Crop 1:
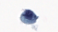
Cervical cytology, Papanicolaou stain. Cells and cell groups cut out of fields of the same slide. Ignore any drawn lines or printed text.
Atypical squamous cells, cannot exclude HSIL (ASC-H). Category: epithelial cell abnormality, squamous.
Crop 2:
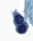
Read as high-grade squamous intraepithelial lesion (HSIL).
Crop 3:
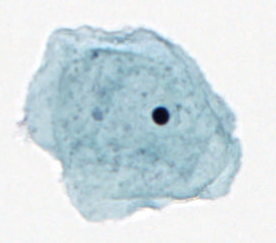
Read as superficial squamous cell(s).
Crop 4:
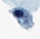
Interpretation: low-grade squamous intraepithelial lesion (LSIL).
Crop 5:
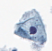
This shows intermediate squamous cell(s).